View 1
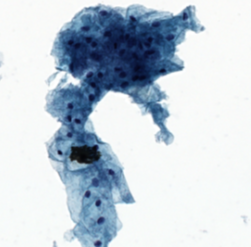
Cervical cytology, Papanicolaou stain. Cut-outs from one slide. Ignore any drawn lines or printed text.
Finding: Gardnerella vaginalis (shift in flora suggestive of bacterial vaginosis)
Category: organism
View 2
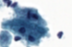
Finding: Gardnerella vaginalis (shift in flora suggestive of bacterial vaginosis)
Category: organism
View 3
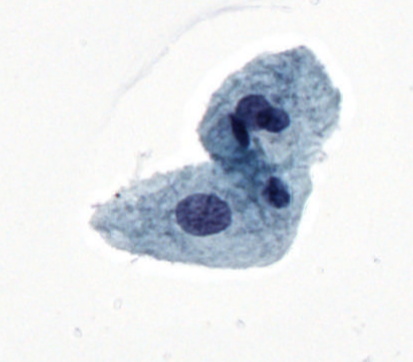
Finding: parabasal cell(s)
Category: normal cellular component
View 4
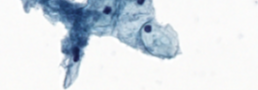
Finding: Gardnerella vaginalis (shift in flora suggestive of bacterial vaginosis)
Category: organism